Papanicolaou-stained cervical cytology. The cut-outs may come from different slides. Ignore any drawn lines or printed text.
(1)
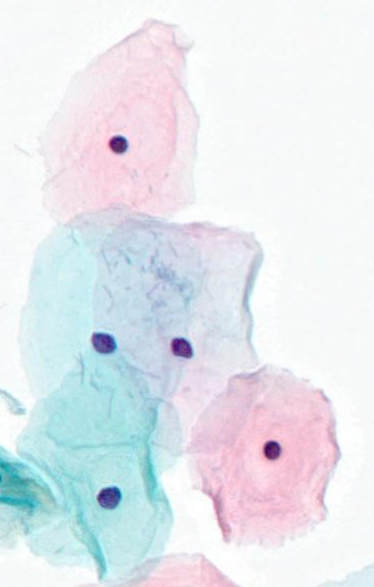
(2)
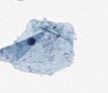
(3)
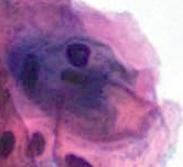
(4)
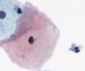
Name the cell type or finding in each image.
Image 1: superficial squamous cell(s)
Image 2: intermediate squamous cell(s)
Image 3: superficial squamous cell(s)
Image 4: superficial squamous cell(s)